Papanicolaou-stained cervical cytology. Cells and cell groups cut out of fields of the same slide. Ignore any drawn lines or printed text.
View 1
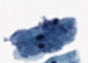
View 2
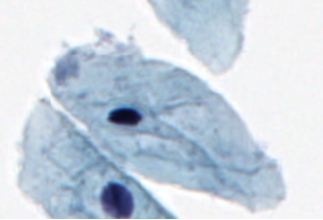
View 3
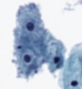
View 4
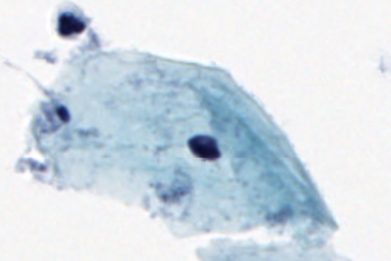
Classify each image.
View 1: Gardnerella vaginalis (shift in flora suggestive of bacterial vaginosis)
View 2: intermediate squamous cell(s)
View 3: Gardnerella vaginalis (shift in flora suggestive of bacterial vaginosis)
View 4: intermediate squamous cell(s)